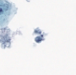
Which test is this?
Cervical cytology, Papanicolaou stain.
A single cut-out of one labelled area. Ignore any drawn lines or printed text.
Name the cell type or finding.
This shows Trichomonas vaginalis.